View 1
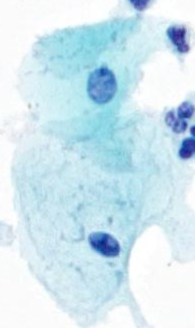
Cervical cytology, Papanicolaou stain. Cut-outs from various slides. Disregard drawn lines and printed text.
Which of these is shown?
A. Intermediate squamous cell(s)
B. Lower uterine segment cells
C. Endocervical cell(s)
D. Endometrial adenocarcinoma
A. Intermediate squamous cell(s)
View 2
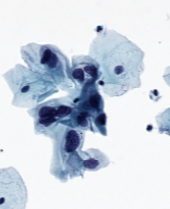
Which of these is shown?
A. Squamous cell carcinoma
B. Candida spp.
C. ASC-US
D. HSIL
D. HSIL